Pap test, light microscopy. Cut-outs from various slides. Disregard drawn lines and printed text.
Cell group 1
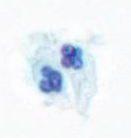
Finding: neutrophil(s)
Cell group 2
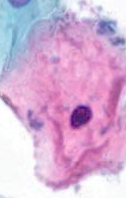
Finding: superficial squamous cell(s)
Category: normal cellular component